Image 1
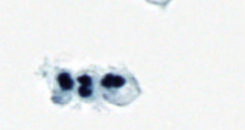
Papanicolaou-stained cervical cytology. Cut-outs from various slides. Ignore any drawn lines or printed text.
Interpretation: polymorphonuclear neutrophil(s).
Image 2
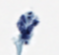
Interpretation: endocervical glandular cell(s).
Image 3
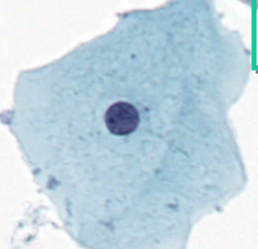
Read as intermediate squamous cell(s).
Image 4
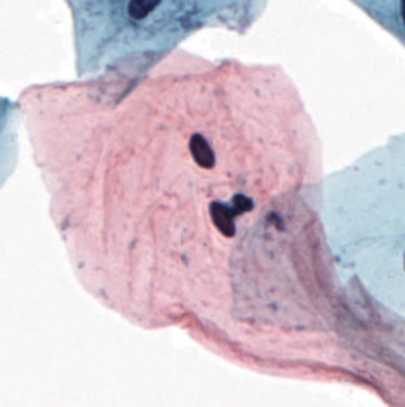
Superficial squamous cell(s).
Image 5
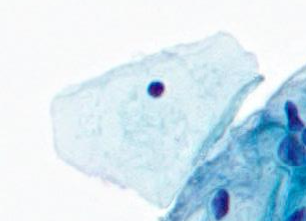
This shows superficial squamous cell(s).